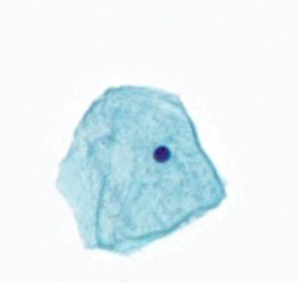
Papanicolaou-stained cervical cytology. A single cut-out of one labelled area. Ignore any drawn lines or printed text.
The finding here is superficial squamous cell(s).